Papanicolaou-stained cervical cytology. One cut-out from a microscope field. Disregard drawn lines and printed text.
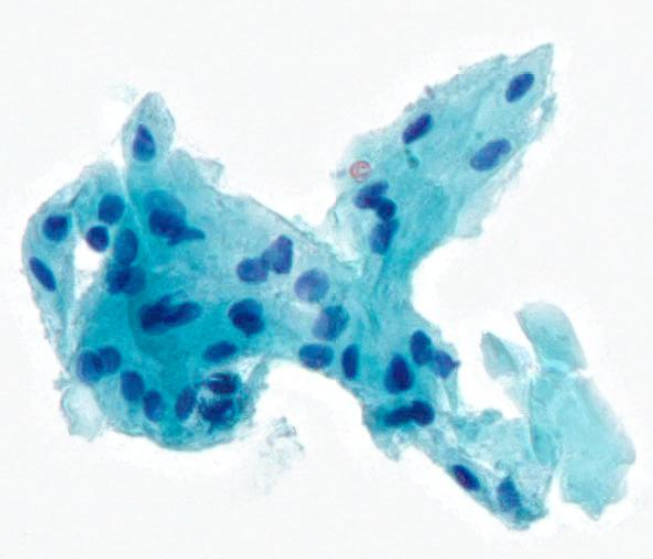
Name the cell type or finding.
This shows squamous metaplasia.